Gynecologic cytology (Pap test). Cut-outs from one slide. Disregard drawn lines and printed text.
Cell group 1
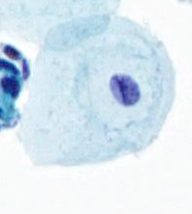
Seen here: intermediate squamous cell(s) (category: normal cellular component).
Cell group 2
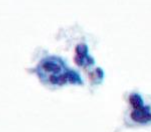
This shows neutrophil(s).
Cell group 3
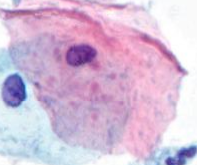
Interpretation: superficial squamous cell(s).
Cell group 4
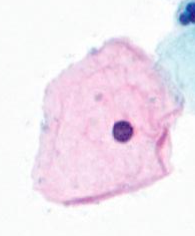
Superficial squamous cell(s). Category: normal cellular component.